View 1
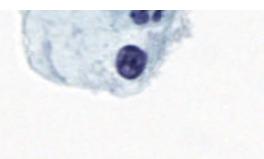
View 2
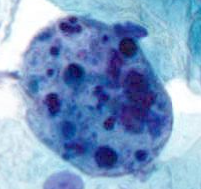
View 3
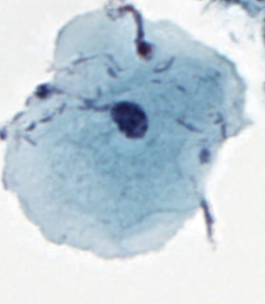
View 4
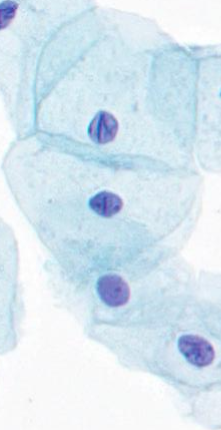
Gynecologic cytology (Pap test).
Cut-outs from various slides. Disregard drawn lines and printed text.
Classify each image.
View 1: intermediate squamous cell(s)
View 2: Trichomonas vaginalis
View 3: intermediate squamous cell(s)
View 4: intermediate squamous cell(s)